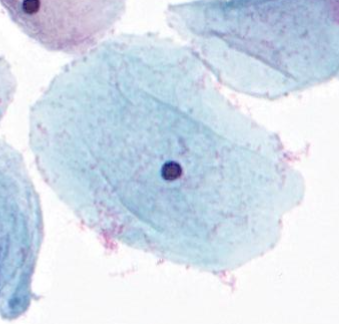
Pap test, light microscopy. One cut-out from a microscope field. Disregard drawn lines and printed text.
{"finding": "superficial squamous cell(s)", "category": "normal cellular component"}